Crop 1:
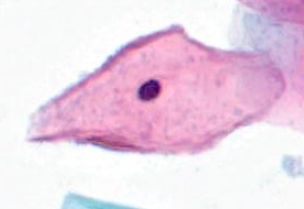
Cervical cytology, Papanicolaou stain.
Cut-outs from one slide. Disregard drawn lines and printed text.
{"finding": "superficial squamous cell(s)", "category": "normal cellular component"}
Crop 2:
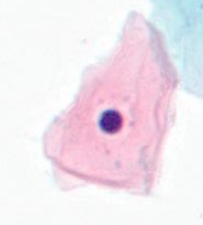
{"finding": "squamous cell(s) with a perinuclear halo"}
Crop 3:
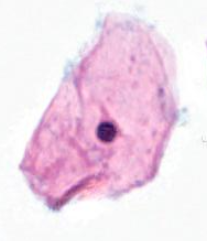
{"finding": "superficial squamous cell(s)", "category": "normal cellular component"}